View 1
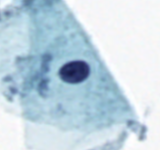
Papanicolaou-stained cervical cytology.
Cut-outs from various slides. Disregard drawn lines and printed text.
Read as superficial squamous cell(s).
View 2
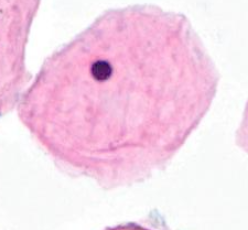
Read as superficial squamous cell(s).
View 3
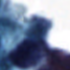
Endocervical glandular cell(s).
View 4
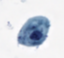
ASC-US.